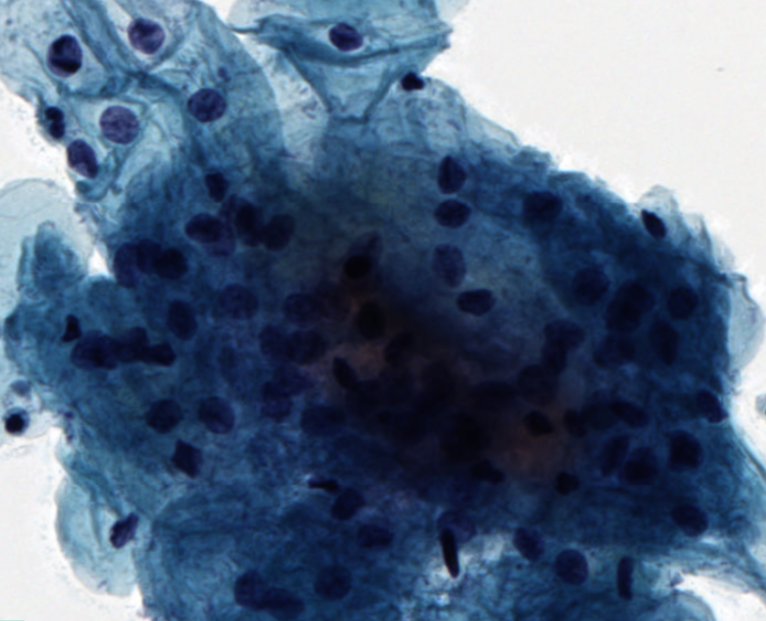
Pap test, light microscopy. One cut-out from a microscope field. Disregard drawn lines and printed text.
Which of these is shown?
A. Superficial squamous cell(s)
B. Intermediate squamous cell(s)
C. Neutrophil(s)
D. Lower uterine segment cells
B. Intermediate squamous cell(s)